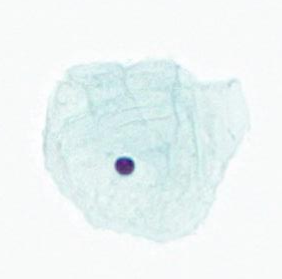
Gynecologic cytology (Pap test).
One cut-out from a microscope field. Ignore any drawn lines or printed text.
The finding here is superficial squamous cell(s).